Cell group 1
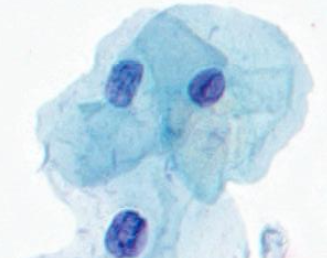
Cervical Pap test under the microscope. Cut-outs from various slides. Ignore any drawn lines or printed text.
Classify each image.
This shows intermediate squamous cell(s).
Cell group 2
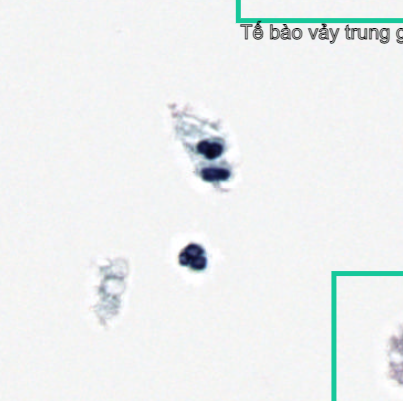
Interpretation: polymorphonuclear neutrophil(s).
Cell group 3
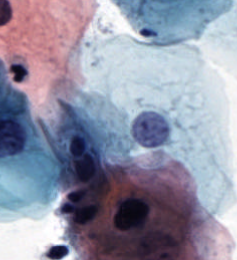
Seen here: intermediate squamous cell(s) (category: normal cellular component).
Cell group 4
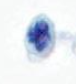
The finding here is polymorphonuclear neutrophil(s).
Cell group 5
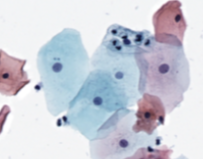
The finding here is intermediate squamous cell(s).
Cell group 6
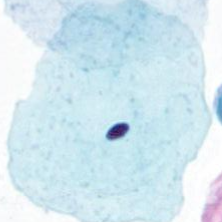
Superficial squamous cell(s). Category: normal cellular component.
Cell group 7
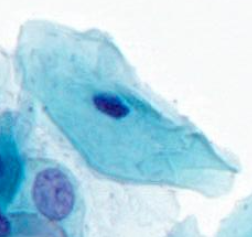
Superficial squamous cell(s). Category: normal cellular component.
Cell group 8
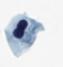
Interpretation: ASC-US.